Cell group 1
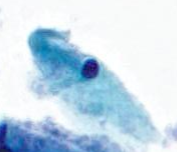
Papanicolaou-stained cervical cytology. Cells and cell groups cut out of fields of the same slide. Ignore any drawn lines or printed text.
Read as superficial squamous cell(s).
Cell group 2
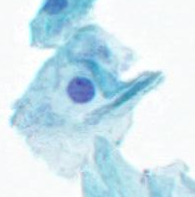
The finding here is intermediate squamous cell(s).
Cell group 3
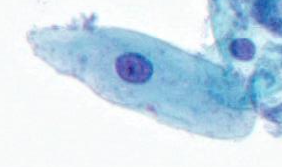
Seen here: squamous metaplasia (category: non-neoplastic finding).
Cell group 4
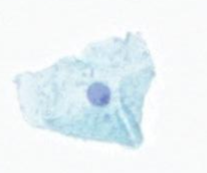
Intermediate squamous cell(s). Category: normal cellular component.